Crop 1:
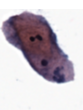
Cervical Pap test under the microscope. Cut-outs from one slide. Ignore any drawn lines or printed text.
Finding: superficial squamous cell(s)
Category: normal cellular component
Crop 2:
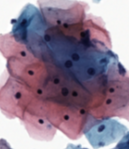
Finding: superficial squamous cell(s)
Category: normal cellular component
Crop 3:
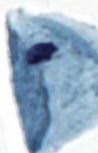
Finding: superficial squamous cell(s)
Category: normal cellular component
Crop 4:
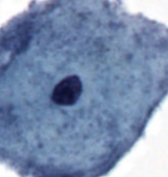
Finding: Gardnerella vaginalis (shift in flora suggestive of bacterial vaginosis)
Category: organism
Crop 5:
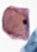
Finding: superficial squamous cell(s)
Category: normal cellular component